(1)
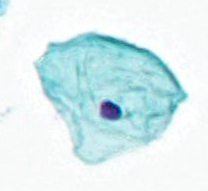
Pap test, light microscopy.
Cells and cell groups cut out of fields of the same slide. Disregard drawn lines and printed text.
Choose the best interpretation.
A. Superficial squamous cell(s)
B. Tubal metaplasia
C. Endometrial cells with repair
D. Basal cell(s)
A. Superficial squamous cell(s)
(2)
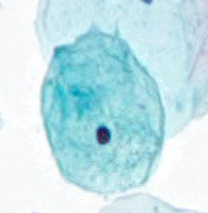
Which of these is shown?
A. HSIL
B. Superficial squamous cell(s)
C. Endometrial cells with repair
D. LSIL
B. Superficial squamous cell(s)
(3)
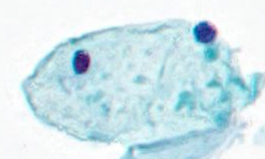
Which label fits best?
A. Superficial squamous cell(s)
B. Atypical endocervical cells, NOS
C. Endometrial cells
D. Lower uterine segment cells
A. Superficial squamous cell(s)